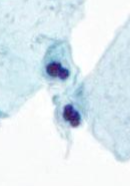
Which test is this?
Papanicolaou-stained cervical cytology.
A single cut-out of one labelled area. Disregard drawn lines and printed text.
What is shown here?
Polymorphonuclear neutrophil(s).